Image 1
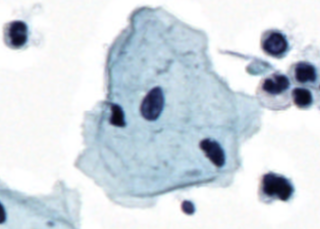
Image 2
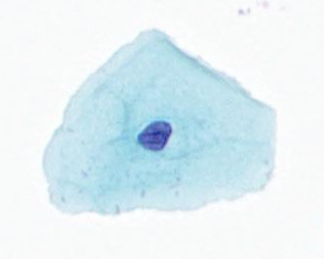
Papanicolaou-stained cervical cytology.
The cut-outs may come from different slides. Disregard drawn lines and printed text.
Image 1: intermediate squamous cell(s)
Image 2: intermediate squamous cell(s)